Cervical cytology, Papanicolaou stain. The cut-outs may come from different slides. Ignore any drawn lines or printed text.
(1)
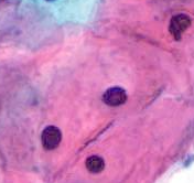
Finding: superficial squamous cell(s)
Category: normal cellular component
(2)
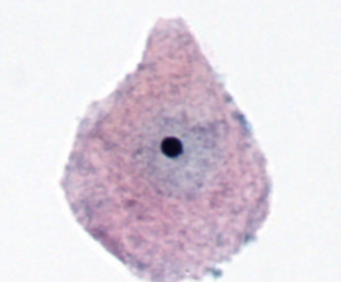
Finding: shift in flora suggestive of bacterial vaginosis
Category: organism
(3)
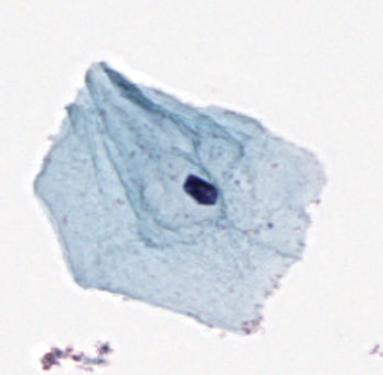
Finding: intermediate squamous cell(s)
Category: normal cellular component
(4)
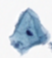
Finding: superficial squamous cell(s)
Category: normal cellular component
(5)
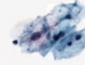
Finding: squamous cell(s) with repair
Category: non-neoplastic finding